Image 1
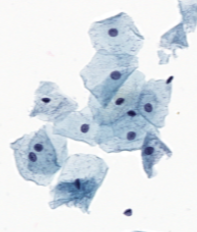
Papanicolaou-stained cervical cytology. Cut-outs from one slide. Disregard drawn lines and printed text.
{"finding": "intermediate squamous cell(s)", "category": "normal cellular component"}
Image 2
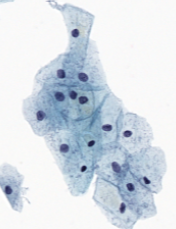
{"finding": "intermediate squamous cell(s)", "category": "normal cellular component"}
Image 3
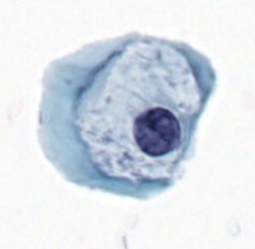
{"finding": "LSIL", "category": "epithelial cell abnormality, squamous"}